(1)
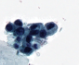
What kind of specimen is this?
Cervical cytology, Papanicolaou stain.
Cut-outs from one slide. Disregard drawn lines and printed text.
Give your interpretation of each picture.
Interpretation: atypical squamous cells, cannot exclude HSIL (ASC-H).
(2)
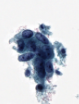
High-grade squamous intraepithelial lesion (HSIL).
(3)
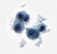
Squamous metaplasia.
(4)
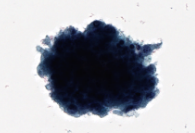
This shows high-grade squamous intraepithelial lesion (HSIL).
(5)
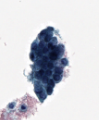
Seen here: high-grade squamous intraepithelial lesion (HSIL) (category: epithelial cell abnormality, squamous).